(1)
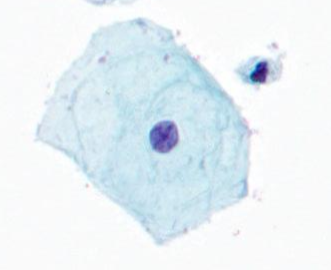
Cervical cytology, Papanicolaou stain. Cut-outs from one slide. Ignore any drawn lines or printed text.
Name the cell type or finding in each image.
Interpretation: intermediate squamous cell(s).
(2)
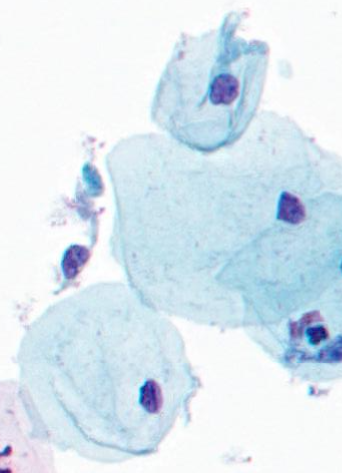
Intermediate squamous cell(s).
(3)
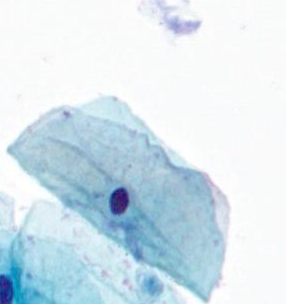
This shows superficial squamous cell(s).
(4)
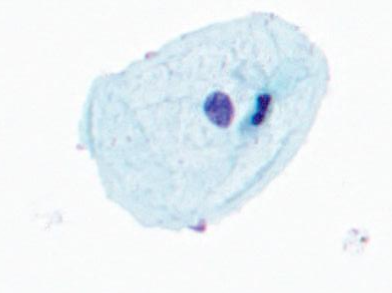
This shows intermediate squamous cell(s).
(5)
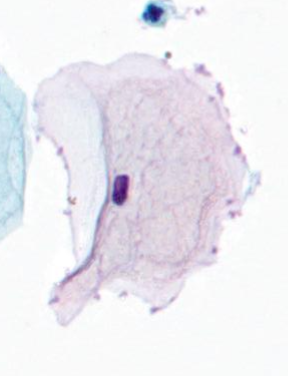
Seen here: superficial squamous cell(s) (category: normal cellular component).